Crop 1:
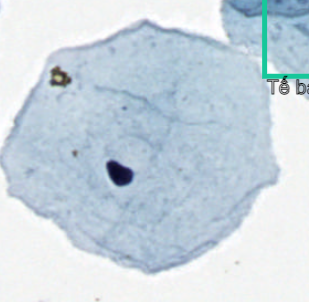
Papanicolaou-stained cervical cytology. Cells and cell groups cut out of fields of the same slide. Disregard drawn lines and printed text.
Superficial squamous cell(s). Category: normal cellular component.
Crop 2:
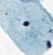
Superficial squamous cell(s).